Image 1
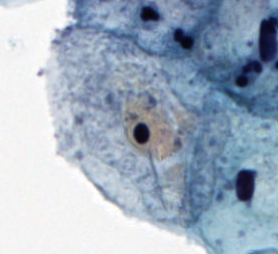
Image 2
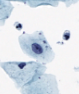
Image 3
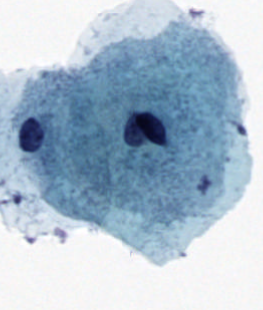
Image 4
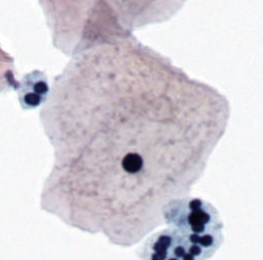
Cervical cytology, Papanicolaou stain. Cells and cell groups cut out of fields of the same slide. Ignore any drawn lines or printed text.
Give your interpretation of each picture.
Image 1: superficial squamous cell(s)
Image 2: intermediate squamous cell(s)
Image 3: intermediate squamous cell(s)
Image 4: superficial squamous cell(s)